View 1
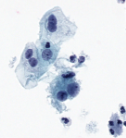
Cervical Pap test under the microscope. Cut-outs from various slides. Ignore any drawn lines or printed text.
Low-grade squamous intraepithelial lesion (LSIL). Category: epithelial cell abnormality, squamous.
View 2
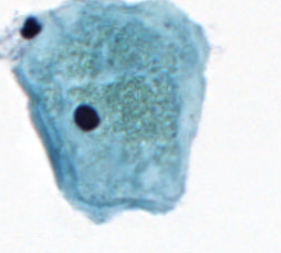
Seen here: superficial squamous cell(s) (category: normal cellular component).
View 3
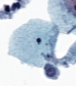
Interpretation: superficial squamous cell(s).
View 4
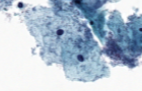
The finding here is Gardnerella vaginalis.
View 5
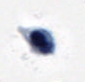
The finding here is neutrophil(s).